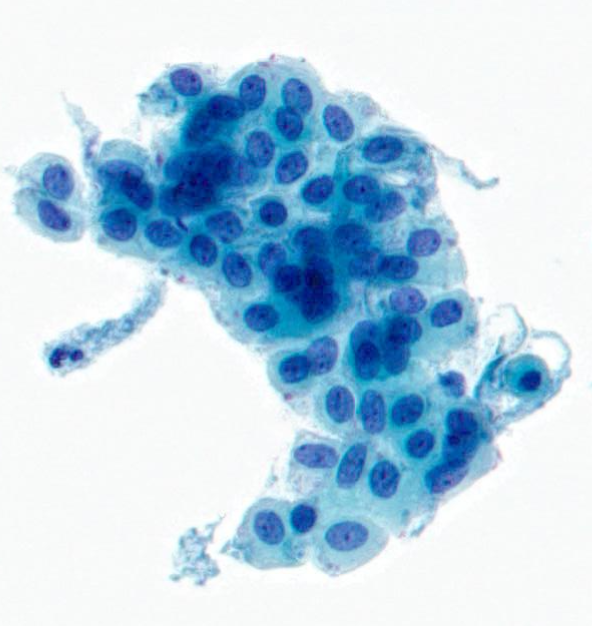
Papanicolaou-stained cervical cytology.
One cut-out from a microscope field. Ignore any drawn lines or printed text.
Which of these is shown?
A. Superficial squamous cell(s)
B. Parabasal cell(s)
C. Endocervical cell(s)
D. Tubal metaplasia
B. Parabasal cell(s)